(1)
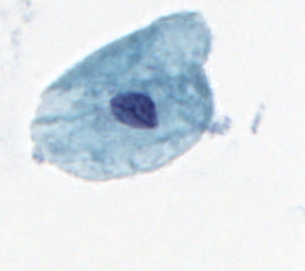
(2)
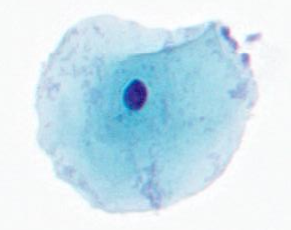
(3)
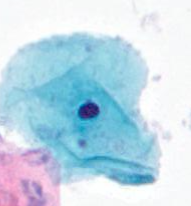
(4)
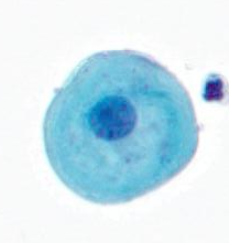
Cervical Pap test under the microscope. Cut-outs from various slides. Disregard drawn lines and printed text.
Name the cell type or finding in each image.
Image 1: intermediate squamous cell(s)
Image 2: superficial squamous cell(s)
Image 3: intermediate squamous cell(s)
Image 4: parabasal cell(s)